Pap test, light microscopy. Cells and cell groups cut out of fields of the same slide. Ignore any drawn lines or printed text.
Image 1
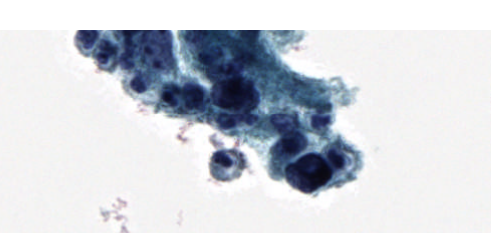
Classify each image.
HSIL.
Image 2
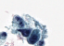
This shows HSIL.
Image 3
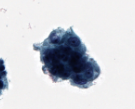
HSIL. Category: epithelial cell abnormality, squamous.
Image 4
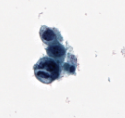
This shows HSIL.
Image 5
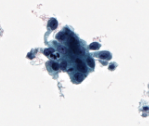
Interpretation: ASC-H.
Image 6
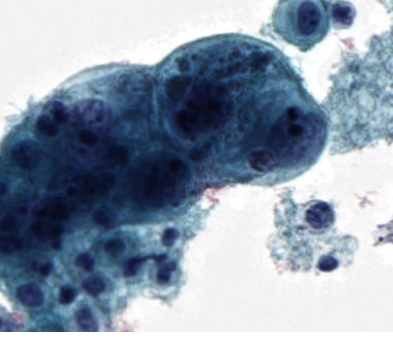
HSIL.